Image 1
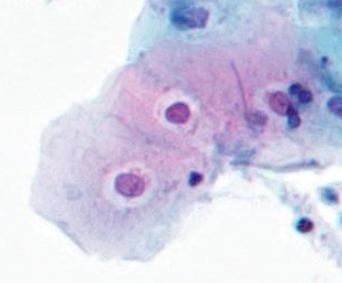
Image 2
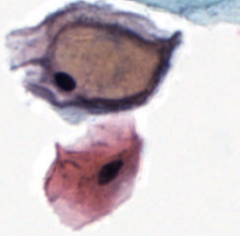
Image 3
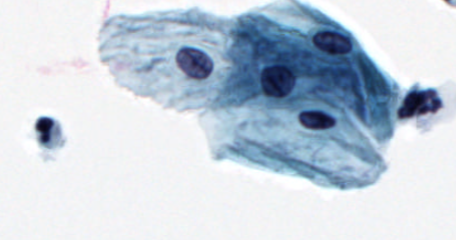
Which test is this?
Pap test, light microscopy.
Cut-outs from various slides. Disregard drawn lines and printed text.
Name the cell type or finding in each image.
Image 1: squamous cell(s) with a perinuclear halo
Image 2: superficial squamous cell(s)
Image 3: intermediate squamous cell(s)